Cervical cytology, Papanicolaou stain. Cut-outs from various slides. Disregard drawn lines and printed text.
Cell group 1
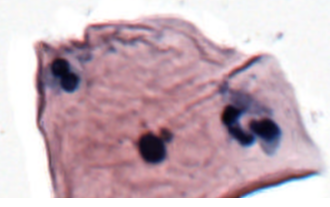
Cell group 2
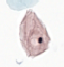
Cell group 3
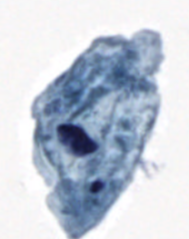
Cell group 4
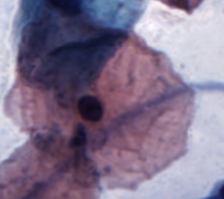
Cell group 1: superficial squamous cell(s)
Cell group 2: superficial squamous cell(s)
Cell group 3: Gardnerella vaginalis
Cell group 4: superficial squamous cell(s)